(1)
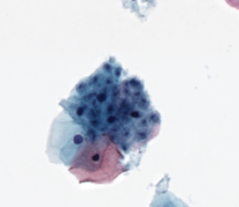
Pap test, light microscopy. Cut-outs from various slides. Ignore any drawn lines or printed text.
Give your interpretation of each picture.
Trichomonas vaginalis.
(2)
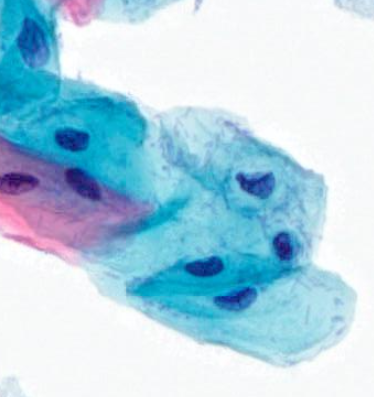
Read as intermediate squamous cell(s).
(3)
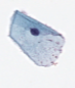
Read as intermediate squamous cell(s).